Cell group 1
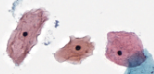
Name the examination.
Cervical cytology, Papanicolaou stain.
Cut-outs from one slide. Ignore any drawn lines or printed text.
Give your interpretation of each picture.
This shows superficial squamous cell(s).
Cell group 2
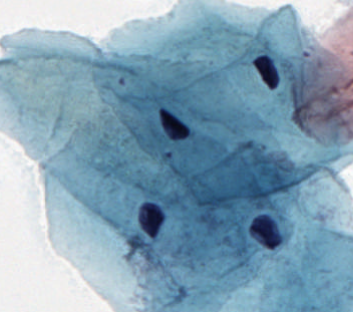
The finding here is intermediate squamous cell(s).
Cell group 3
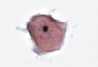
This shows superficial squamous cell(s).
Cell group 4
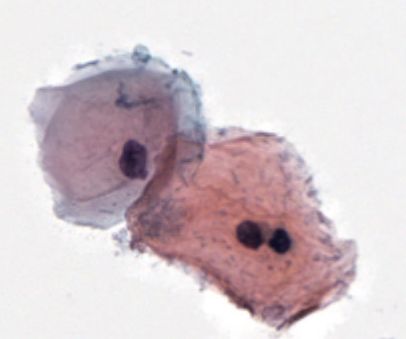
Superficial squamous cell(s).
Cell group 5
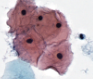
The finding here is superficial squamous cell(s).
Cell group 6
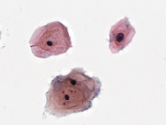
The finding here is superficial squamous cell(s).
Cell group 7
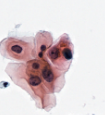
Read as LSIL.
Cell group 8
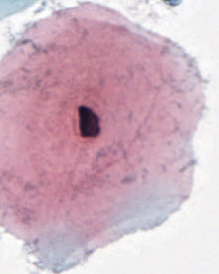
Superficial squamous cell(s). Category: normal cellular component.